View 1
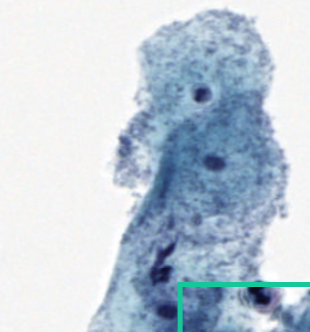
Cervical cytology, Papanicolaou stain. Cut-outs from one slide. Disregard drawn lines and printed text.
Finding: shift in flora suggestive of bacterial vaginosis
Category: organism
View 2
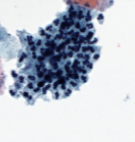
Finding: polymorphonuclear neutrophil(s)
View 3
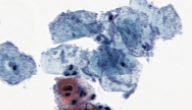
Finding: shift in flora suggestive of bacterial vaginosis
Category: organism
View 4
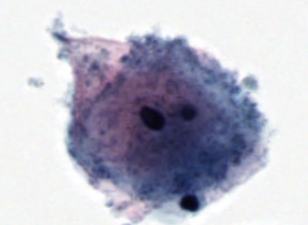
Finding: shift in flora suggestive of bacterial vaginosis
Category: organism